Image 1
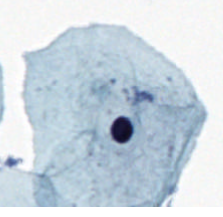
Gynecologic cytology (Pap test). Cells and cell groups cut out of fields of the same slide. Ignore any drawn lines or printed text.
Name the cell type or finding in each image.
Superficial squamous cell(s). Category: normal cellular component.
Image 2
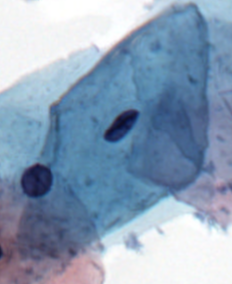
This shows superficial squamous cell(s).